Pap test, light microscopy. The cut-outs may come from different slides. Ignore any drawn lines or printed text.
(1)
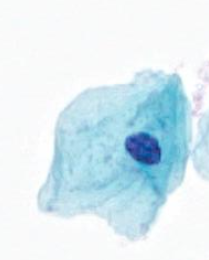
{"finding": "intermediate squamous cell(s)", "category": "normal cellular component"}
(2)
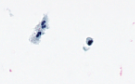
{"finding": "neutrophil(s)"}